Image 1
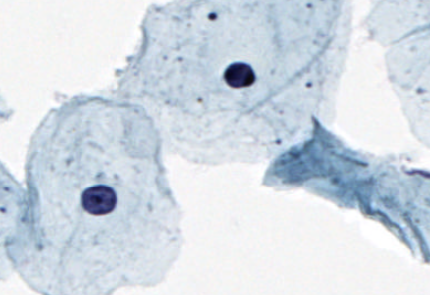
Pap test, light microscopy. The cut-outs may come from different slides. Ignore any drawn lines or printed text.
{"finding": "intermediate squamous cell(s)", "category": "normal cellular component"}
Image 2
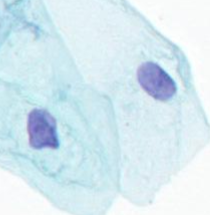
{"finding": "intermediate squamous cell(s)", "category": "normal cellular component"}
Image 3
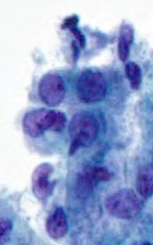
{"finding": "endocervical cell(s)", "category": "normal cellular component"}